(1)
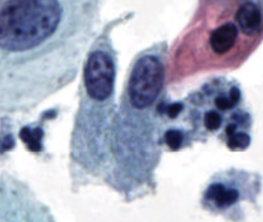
Cervical Pap test under the microscope.
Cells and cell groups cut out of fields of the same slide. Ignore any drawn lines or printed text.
The finding here is endocervical glandular cell(s).
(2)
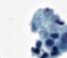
Trichomonas vaginalis. Category: organism.
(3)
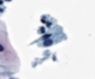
Seen here: endocervical glandular cell(s) (category: normal cellular component).
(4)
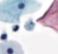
This shows Trichomonas vaginalis.
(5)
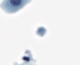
Seen here: Trichomonas vaginalis (category: organism).